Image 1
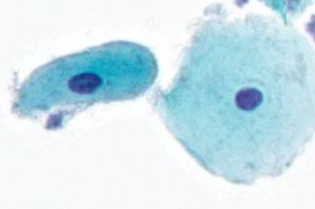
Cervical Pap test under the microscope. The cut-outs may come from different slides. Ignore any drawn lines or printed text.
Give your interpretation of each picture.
This shows intermediate squamous cell(s).
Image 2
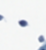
Trichomonas vaginalis. Category: organism.
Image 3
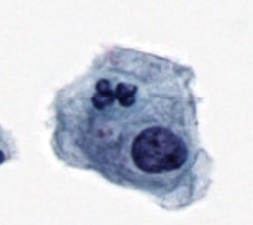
ASC-US. Category: epithelial cell abnormality, squamous.